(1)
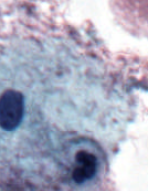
Papanicolaou-stained cervical cytology.
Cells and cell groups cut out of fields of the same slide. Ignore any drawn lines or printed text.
{"finding": "intermediate squamous cell(s)", "category": "normal cellular component"}
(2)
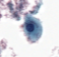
{"finding": "squamous metaplasia", "category": "non-neoplastic finding"}
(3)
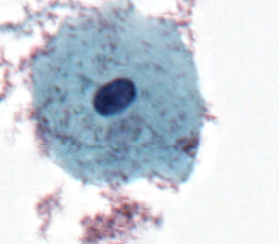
{"finding": "intermediate squamous cell(s)", "category": "normal cellular component"}